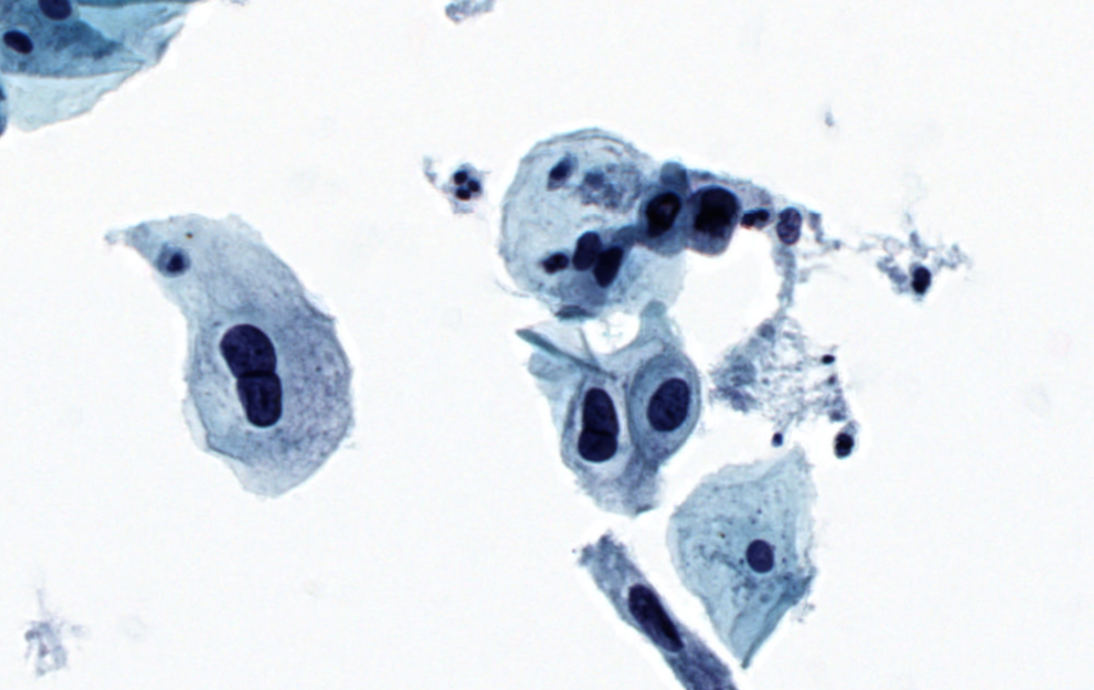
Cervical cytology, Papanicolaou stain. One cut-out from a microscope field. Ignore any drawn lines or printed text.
Seen here: HSIL (category: epithelial cell abnormality, squamous).